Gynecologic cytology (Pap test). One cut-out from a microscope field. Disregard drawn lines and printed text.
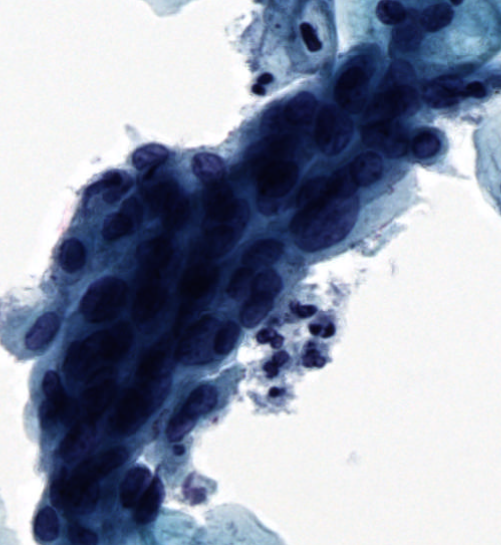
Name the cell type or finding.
High-grade squamous intraepithelial lesion (HSIL).